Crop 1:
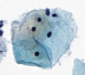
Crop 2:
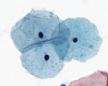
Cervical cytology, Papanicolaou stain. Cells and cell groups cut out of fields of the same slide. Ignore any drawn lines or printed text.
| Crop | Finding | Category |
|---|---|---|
| 1 | superficial squamous cell(s) | normal cellular component |
| 2 | superficial squamous cell(s) | normal cellular component |